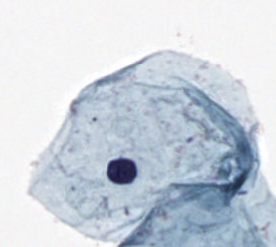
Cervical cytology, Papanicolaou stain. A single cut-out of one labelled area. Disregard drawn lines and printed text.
Intermediate squamous cell(s). Category: normal cellular component.